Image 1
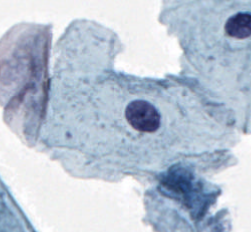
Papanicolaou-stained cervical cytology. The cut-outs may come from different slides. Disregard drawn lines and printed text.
{"finding": "intermediate squamous cell(s)", "category": "normal cellular component"}
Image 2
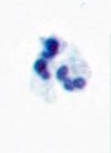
{"finding": "neutrophil(s)"}